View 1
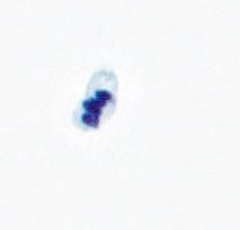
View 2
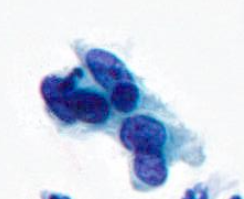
Papanicolaou-stained cervical cytology.
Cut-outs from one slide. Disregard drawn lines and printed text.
View 1: polymorphonuclear neutrophil(s)
View 2: adenocarcinoma in situ